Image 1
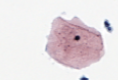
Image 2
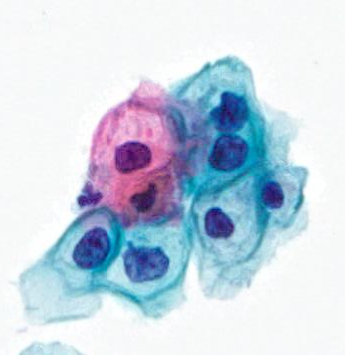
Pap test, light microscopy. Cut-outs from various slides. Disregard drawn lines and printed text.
Image 1: superficial squamous cell(s)
Image 2: LSIL